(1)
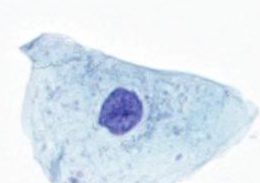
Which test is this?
Cervical cytology, Papanicolaou stain.
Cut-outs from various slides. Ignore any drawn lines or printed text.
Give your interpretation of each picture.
Seen here: intermediate squamous cell(s) (category: normal cellular component).
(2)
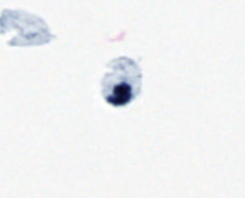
The finding here is polymorphonuclear neutrophil(s).
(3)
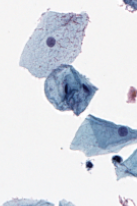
The finding here is intermediate squamous cell(s).
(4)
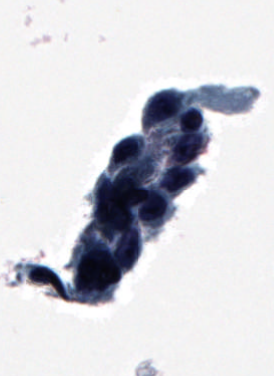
The finding here is atypical glandular cells, NOS.
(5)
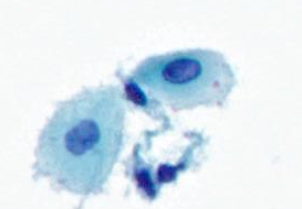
Read as parabasal cell(s).
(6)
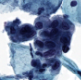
The finding here is high-grade squamous intraepithelial lesion (HSIL).